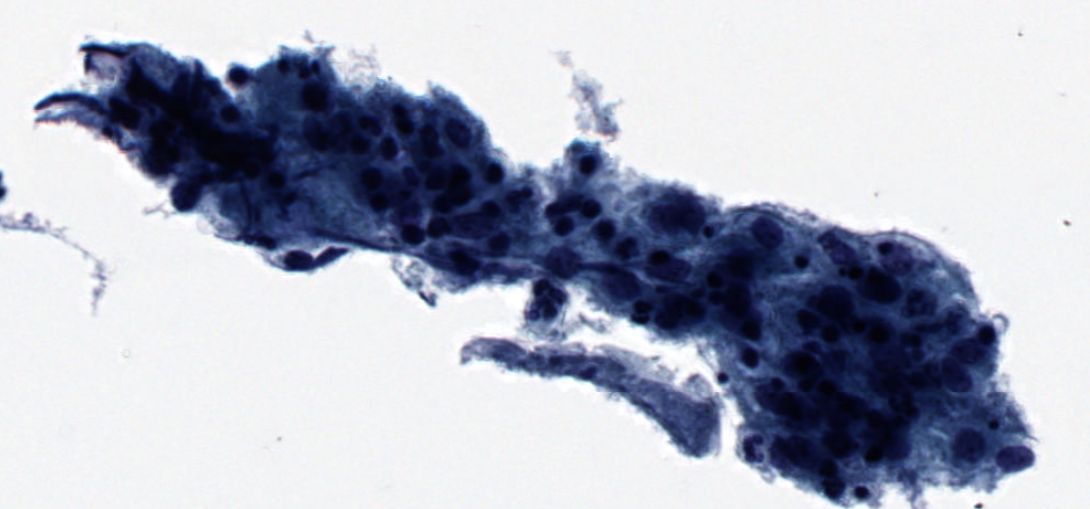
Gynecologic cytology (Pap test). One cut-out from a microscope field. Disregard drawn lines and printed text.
{"finding": "parabasal cell(s)", "category": "normal cellular component"}